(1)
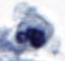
Pap test, light microscopy.
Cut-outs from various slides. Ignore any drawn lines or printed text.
{"finding": "neutrophil(s)"}
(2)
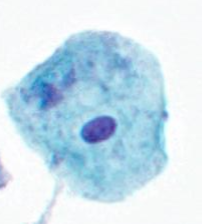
{"finding": "intermediate squamous cell(s)", "category": "normal cellular component"}
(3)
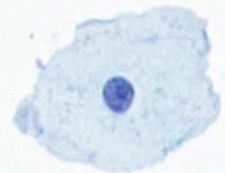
{"finding": "intermediate squamous cell(s)", "category": "normal cellular component"}
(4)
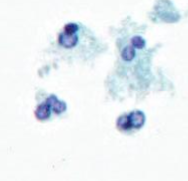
{"finding": "neutrophil(s)"}